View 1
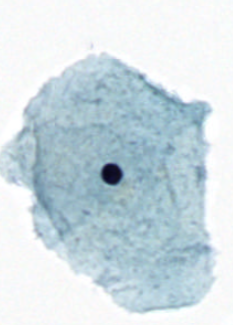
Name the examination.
Papanicolaou-stained cervical cytology.
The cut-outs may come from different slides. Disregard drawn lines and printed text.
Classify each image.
Superficial squamous cell(s).
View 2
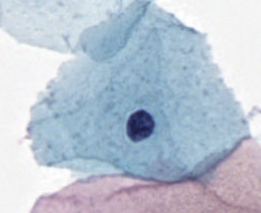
The finding here is intermediate squamous cell(s).
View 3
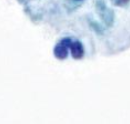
Interpretation: polymorphonuclear neutrophil(s).
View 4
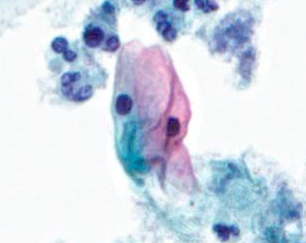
Superficial squamous cell(s). Category: normal cellular component.
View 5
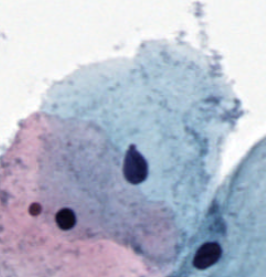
Interpretation: superficial squamous cell(s).
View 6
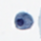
The finding here is parabasal cell(s).